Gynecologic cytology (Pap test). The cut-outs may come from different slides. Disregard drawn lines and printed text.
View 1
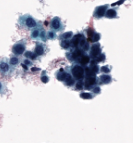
{"finding": "squamous cell carcinoma", "category": "epithelial cell abnormality, squamous"}
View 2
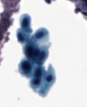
{"finding": "squamous metaplasia", "category": "non-neoplastic finding"}
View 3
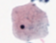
{"finding": "superficial squamous cell(s)", "category": "normal cellular component"}
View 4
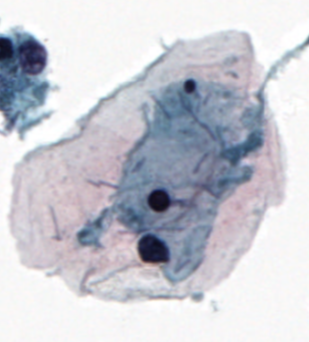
{"finding": "superficial squamous cell(s)", "category": "normal cellular component"}
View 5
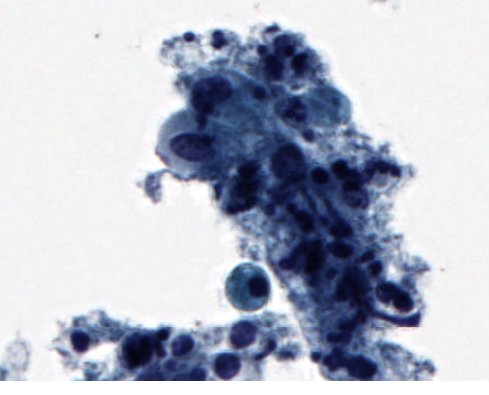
{"finding": "parabasal cell(s)", "category": "normal cellular component"}
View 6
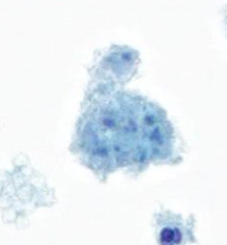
{"finding": "Trichomonas vaginalis", "category": "organism"}
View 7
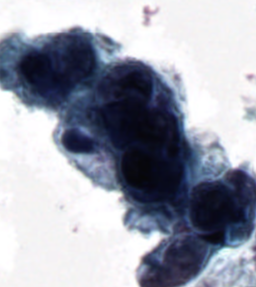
{"finding": "squamous cell carcinoma", "category": "epithelial cell abnormality, squamous"}
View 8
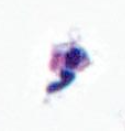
{"finding": "neutrophil(s)"}